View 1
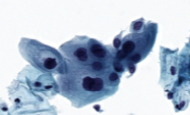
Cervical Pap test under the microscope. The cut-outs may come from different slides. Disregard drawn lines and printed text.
Seen here: atypical squamous cells of undetermined significance (ASC-US) (category: epithelial cell abnormality, squamous).
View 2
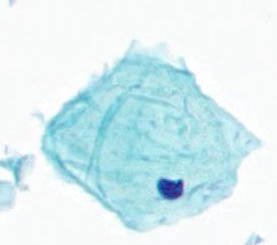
This shows superficial squamous cell(s).
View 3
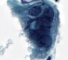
Read as cell(s) infected with herpes simplex virus (HSV).
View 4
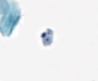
Trichomonas vaginalis. Category: organism.
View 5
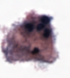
This shows Gardnerella vaginalis (shift in flora suggestive of bacterial vaginosis).
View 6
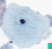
Superficial squamous cell(s).
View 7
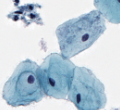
Read as intermediate squamous cell(s).
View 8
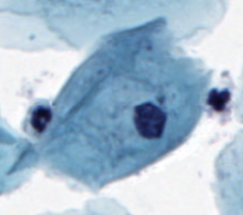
Intermediate squamous cell(s). Category: normal cellular component.